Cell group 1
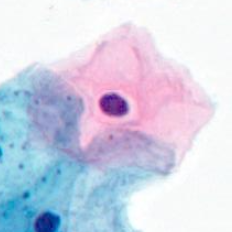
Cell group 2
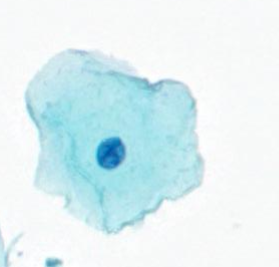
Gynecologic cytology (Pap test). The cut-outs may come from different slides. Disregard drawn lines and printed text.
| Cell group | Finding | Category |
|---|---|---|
| 1 | intermediate squamous cell(s) | normal cellular component |
| 2 | intermediate squamous cell(s) | normal cellular component |